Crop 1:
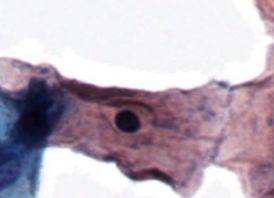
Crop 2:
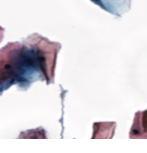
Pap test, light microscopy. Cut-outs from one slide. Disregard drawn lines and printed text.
Crop 1: superficial squamous cell(s)
Crop 2: fungal organisms morphologically consistent with Candida spp.